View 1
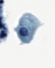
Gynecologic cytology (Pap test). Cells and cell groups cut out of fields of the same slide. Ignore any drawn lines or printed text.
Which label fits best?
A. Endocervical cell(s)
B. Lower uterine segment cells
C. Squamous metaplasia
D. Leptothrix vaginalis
C. Squamous metaplasia
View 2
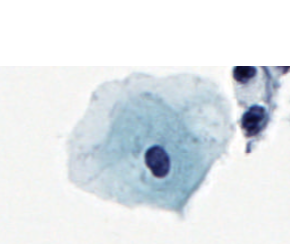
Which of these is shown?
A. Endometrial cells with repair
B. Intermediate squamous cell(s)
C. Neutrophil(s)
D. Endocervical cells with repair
B. Intermediate squamous cell(s)